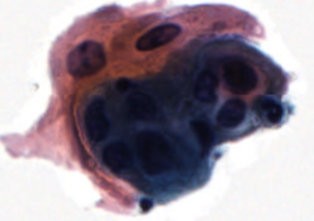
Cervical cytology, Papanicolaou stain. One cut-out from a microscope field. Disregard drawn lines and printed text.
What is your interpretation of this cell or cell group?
The finding here is ASC-US.